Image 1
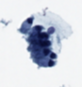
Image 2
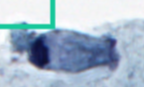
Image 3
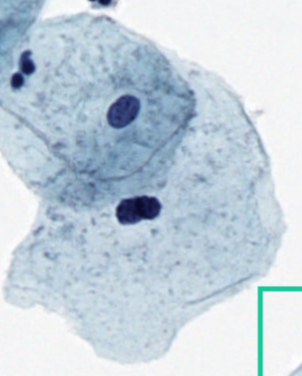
Papanicolaou-stained cervical cytology.
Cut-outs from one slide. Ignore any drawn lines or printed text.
Image 1: endocervical glandular cell(s)
Image 2: endocervical glandular cell(s)
Image 3: superficial squamous cell(s)